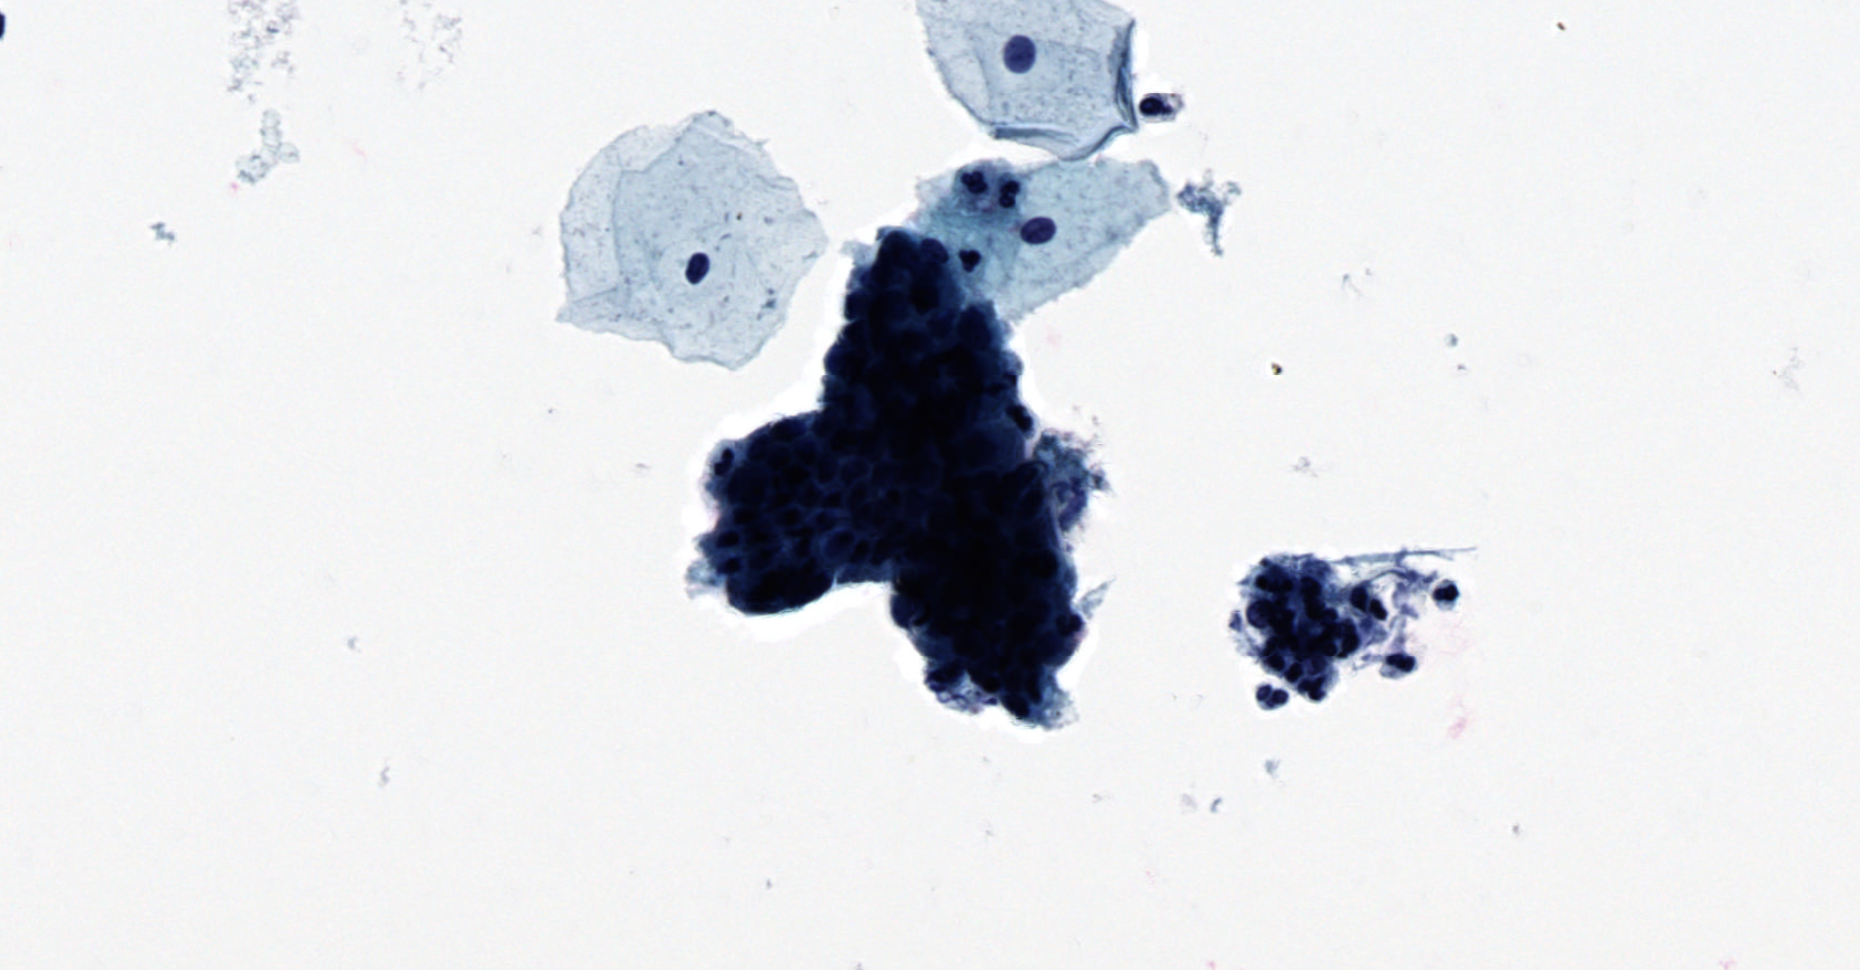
Papanicolaou-stained cervical cytology.
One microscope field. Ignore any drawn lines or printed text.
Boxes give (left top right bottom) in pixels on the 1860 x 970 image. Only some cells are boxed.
1. Endometrial cells: (663 204 1157 766)
2. Intermediate squamous cell(s): (903 0 1236 167)
3. Neutrophil(s): (1215 517 1486 757)